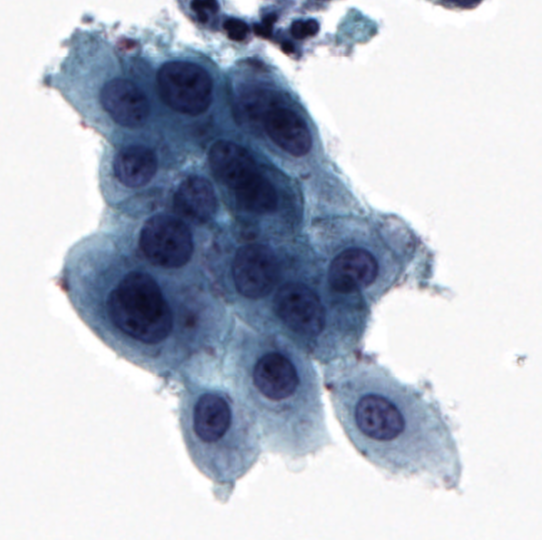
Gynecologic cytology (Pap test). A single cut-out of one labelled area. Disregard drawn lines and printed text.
Finding: squamous metaplasia
Category: non-neoplastic finding